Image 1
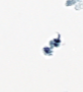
Cervical Pap test under the microscope.
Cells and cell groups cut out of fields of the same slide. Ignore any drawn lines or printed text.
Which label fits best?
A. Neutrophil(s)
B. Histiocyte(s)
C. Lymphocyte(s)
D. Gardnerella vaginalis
A. Neutrophil(s)
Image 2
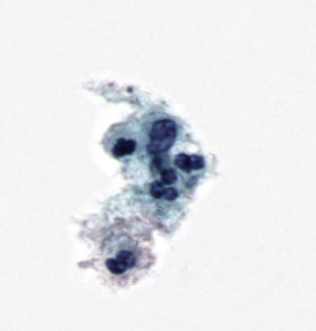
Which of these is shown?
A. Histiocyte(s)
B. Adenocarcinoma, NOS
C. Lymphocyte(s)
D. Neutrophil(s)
D. Neutrophil(s)
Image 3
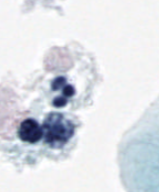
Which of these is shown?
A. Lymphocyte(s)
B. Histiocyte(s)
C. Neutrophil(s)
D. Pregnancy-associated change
C. Neutrophil(s)